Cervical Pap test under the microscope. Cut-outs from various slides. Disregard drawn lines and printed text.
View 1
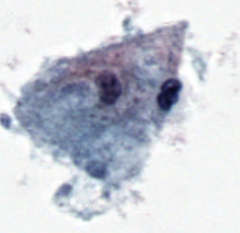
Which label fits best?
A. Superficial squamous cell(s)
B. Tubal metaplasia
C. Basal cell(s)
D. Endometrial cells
A. Superficial squamous cell(s)
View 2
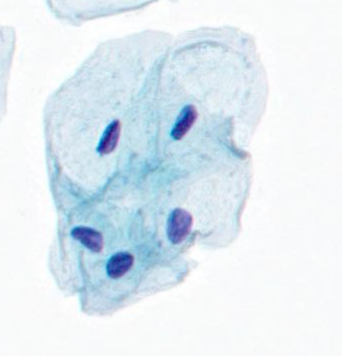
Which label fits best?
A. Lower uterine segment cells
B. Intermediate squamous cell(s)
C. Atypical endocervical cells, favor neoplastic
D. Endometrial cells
B. Intermediate squamous cell(s)